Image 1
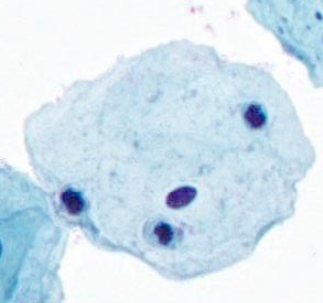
Gynecologic cytology (Pap test).
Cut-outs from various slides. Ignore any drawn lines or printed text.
The finding here is superficial squamous cell(s).
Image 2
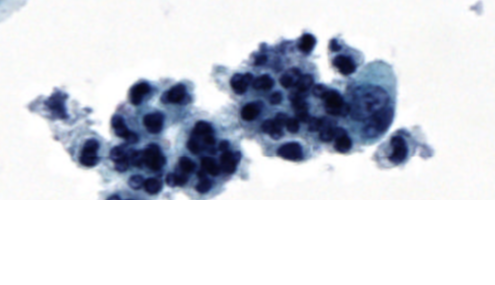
Interpretation: neutrophil(s).
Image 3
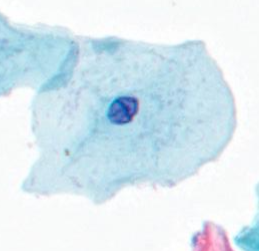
Intermediate squamous cell(s).
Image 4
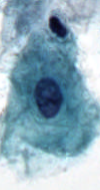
This shows intermediate squamous cell(s).